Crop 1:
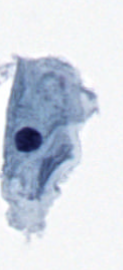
Gynecologic cytology (Pap test).
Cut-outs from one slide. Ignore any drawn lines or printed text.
Read as intermediate squamous cell(s).
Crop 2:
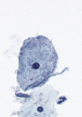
Gardnerella vaginalis. Category: organism.
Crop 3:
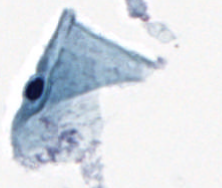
Interpretation: intermediate squamous cell(s).
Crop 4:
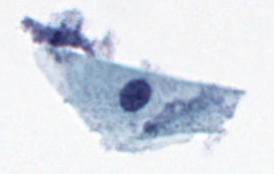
Seen here: intermediate squamous cell(s) (category: normal cellular component).
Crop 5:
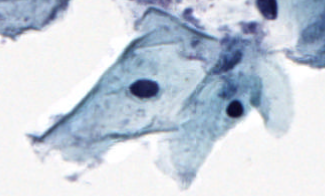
Read as intermediate squamous cell(s).
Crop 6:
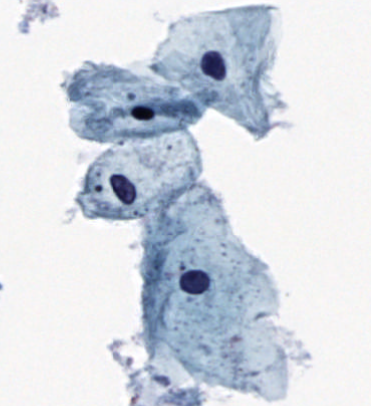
Intermediate squamous cell(s).